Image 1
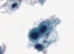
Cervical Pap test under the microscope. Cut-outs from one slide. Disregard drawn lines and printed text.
This shows basal cell(s).
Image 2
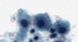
Interpretation: squamous metaplasia.
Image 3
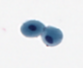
Interpretation: parabasal cell(s).
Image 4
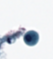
The finding here is basal cell(s).
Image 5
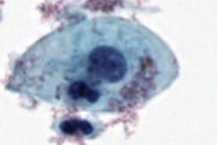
Interpretation: parabasal cell(s).
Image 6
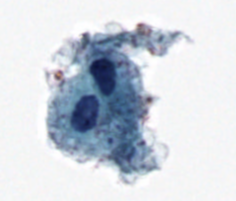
Seen here: squamous metaplasia (category: non-neoplastic finding).